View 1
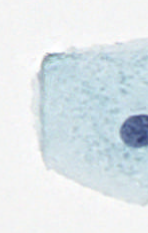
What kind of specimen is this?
Gynecologic cytology (Pap test).
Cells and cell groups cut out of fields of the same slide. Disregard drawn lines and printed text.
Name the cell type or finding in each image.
Intermediate squamous cell(s). Category: normal cellular component.
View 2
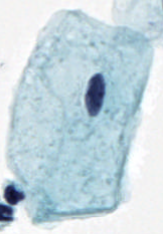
This shows intermediate squamous cell(s).
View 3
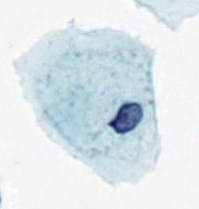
This shows intermediate squamous cell(s).
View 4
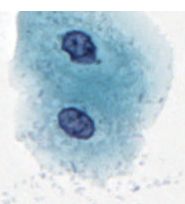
The finding here is intermediate squamous cell(s).
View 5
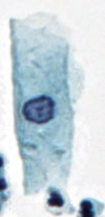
Read as intermediate squamous cell(s).